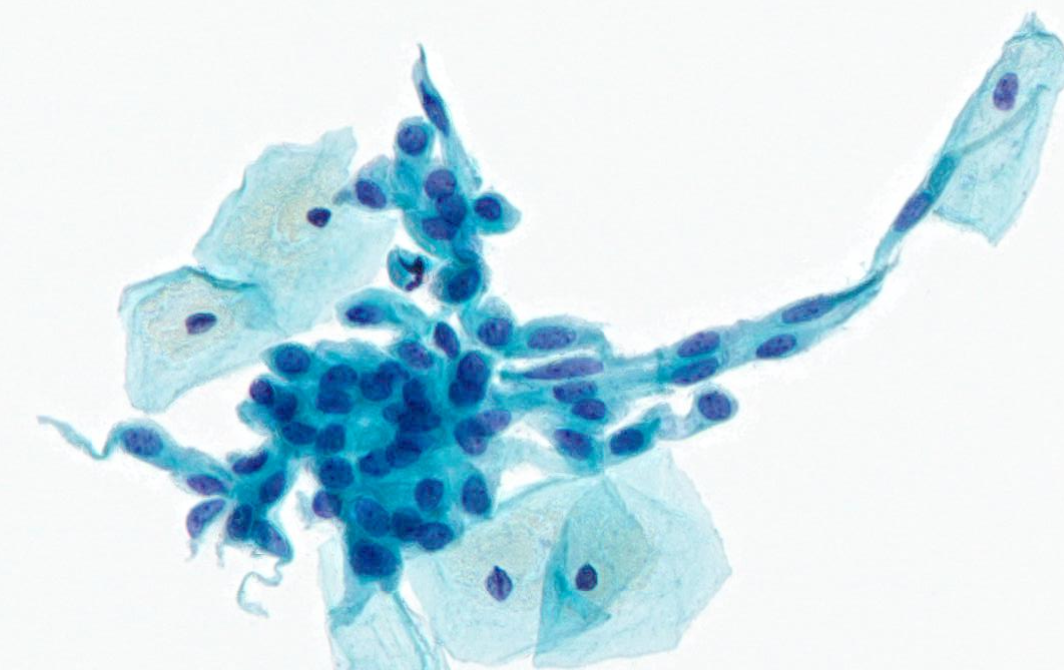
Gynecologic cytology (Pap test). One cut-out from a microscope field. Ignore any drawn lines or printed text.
Finding: squamous metaplasia
Category: non-neoplastic finding